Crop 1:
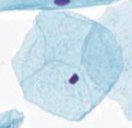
Pap test, light microscopy.
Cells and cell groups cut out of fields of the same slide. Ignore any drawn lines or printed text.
{"finding": "superficial squamous cell(s)", "category": "normal cellular component"}
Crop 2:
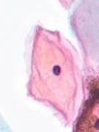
{"finding": "superficial squamous cell(s)", "category": "normal cellular component"}
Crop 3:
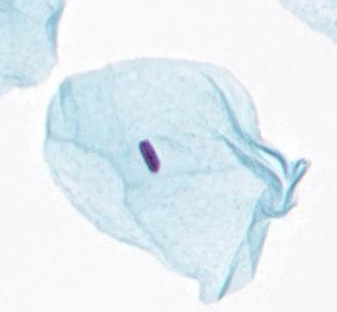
{"finding": "superficial squamous cell(s)", "category": "normal cellular component"}